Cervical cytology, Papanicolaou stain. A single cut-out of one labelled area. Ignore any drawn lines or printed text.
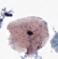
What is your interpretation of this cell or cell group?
This shows superficial squamous cell(s).